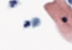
Gynecologic cytology (Pap test).
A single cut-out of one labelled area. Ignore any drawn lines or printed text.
{"finding": "Trichomonas vaginalis", "category": "organism"}